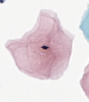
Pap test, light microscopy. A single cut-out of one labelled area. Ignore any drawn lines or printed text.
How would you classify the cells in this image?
Interpretation: superficial squamous cell(s).